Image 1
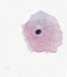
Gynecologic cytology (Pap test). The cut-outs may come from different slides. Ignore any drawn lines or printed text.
Interpretation: superficial squamous cell(s).
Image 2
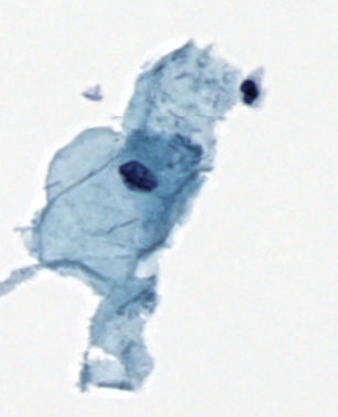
This shows intermediate squamous cell(s).
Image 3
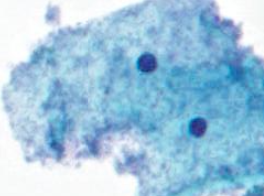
This shows Gardnerella vaginalis.
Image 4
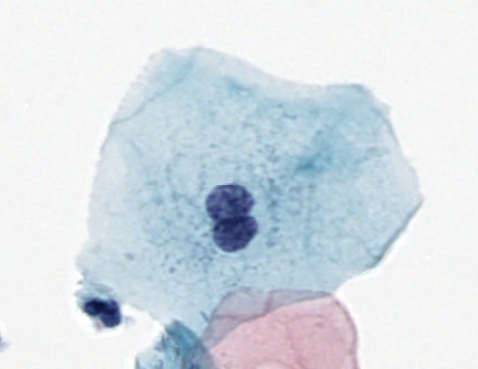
Seen here: intermediate squamous cell(s) (category: normal cellular component).
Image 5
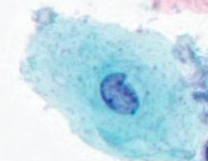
Read as atypical squamous cells of undetermined significance (ASC-US).
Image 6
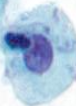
This shows squamous metaplasia.